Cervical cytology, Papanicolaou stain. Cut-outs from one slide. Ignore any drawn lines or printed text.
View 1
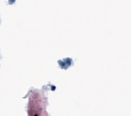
Finding: Trichomonas vaginalis
Category: organism
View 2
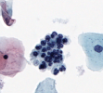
Finding: endocervical cell(s)
Category: normal cellular component
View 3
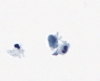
Finding: Trichomonas vaginalis
Category: organism